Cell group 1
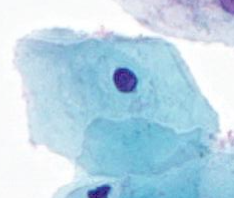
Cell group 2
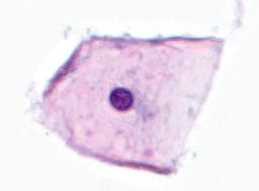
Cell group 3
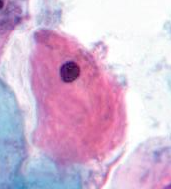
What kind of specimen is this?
Papanicolaou-stained cervical cytology.
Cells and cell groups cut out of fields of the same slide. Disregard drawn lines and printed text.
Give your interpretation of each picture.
Cell group 1: intermediate squamous cell(s)
Cell group 2: superficial squamous cell(s)
Cell group 3: superficial squamous cell(s)